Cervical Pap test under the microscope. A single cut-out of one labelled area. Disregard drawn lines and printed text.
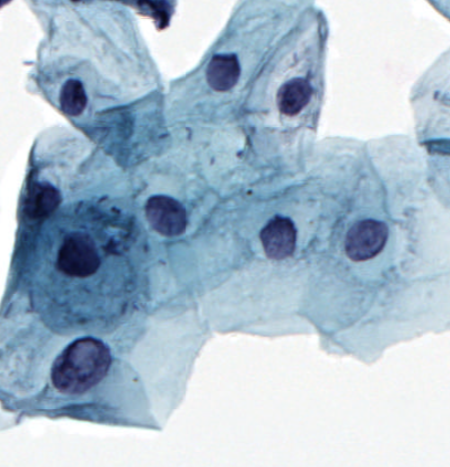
Intermediate squamous cell(s).